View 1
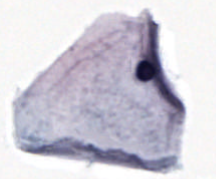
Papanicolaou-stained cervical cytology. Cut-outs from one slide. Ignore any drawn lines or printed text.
{"finding": "superficial squamous cell(s)", "category": "normal cellular component"}
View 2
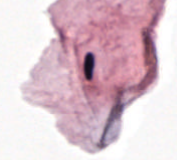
{"finding": "superficial squamous cell(s)", "category": "normal cellular component"}
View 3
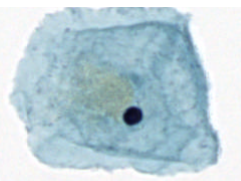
{"finding": "superficial squamous cell(s)", "category": "normal cellular component"}
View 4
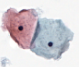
{"finding": "superficial squamous cell(s)", "category": "normal cellular component"}